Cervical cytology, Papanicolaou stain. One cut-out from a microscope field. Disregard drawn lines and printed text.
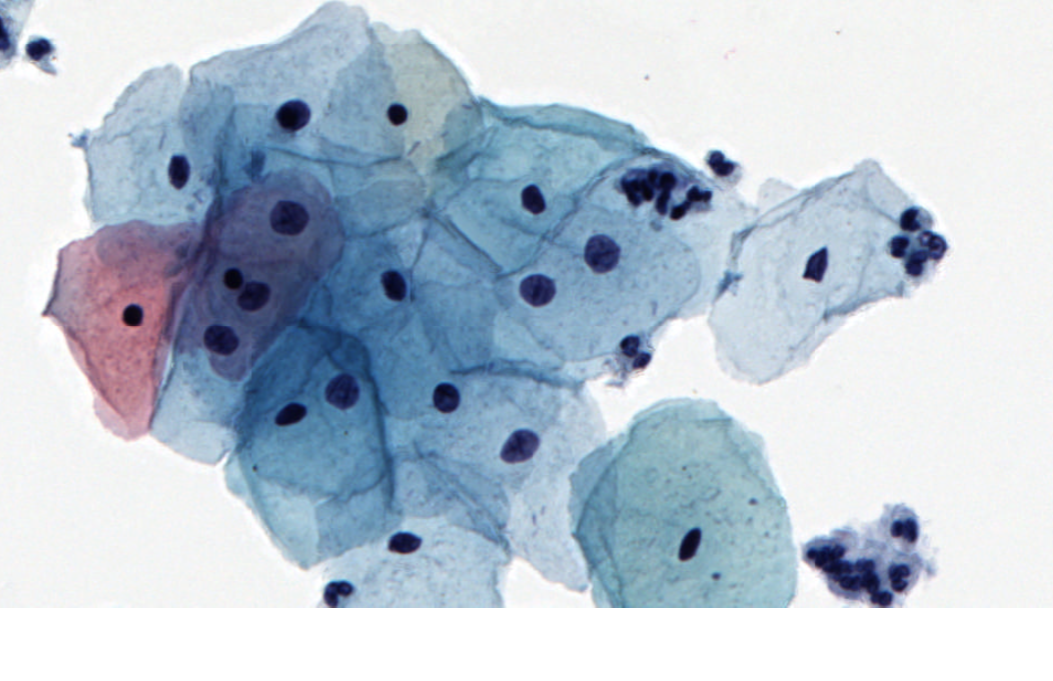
{"finding": "intermediate squamous cell(s)", "category": "normal cellular component"}